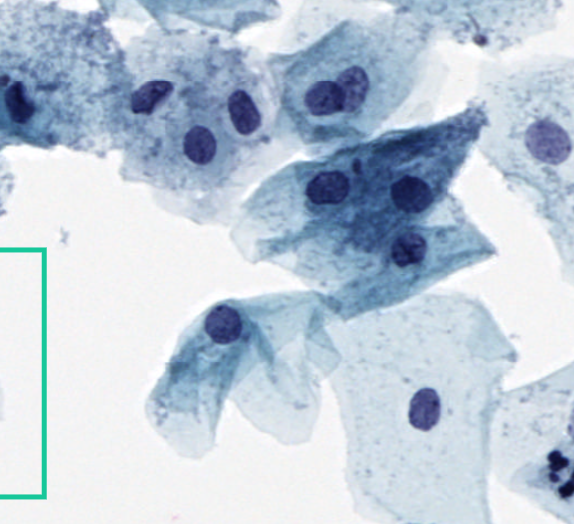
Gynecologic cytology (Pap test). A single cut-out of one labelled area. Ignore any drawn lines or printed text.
Intermediate squamous cell(s). Category: normal cellular component.